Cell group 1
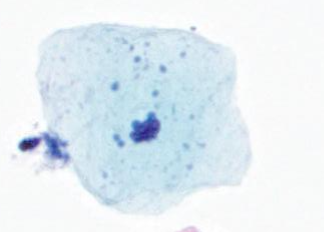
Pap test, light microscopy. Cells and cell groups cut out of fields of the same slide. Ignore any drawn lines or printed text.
Finding: intermediate squamous cell(s)
Category: normal cellular component
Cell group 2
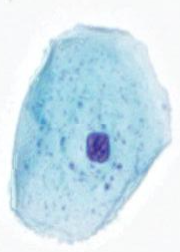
Finding: intermediate squamous cell(s)
Category: normal cellular component